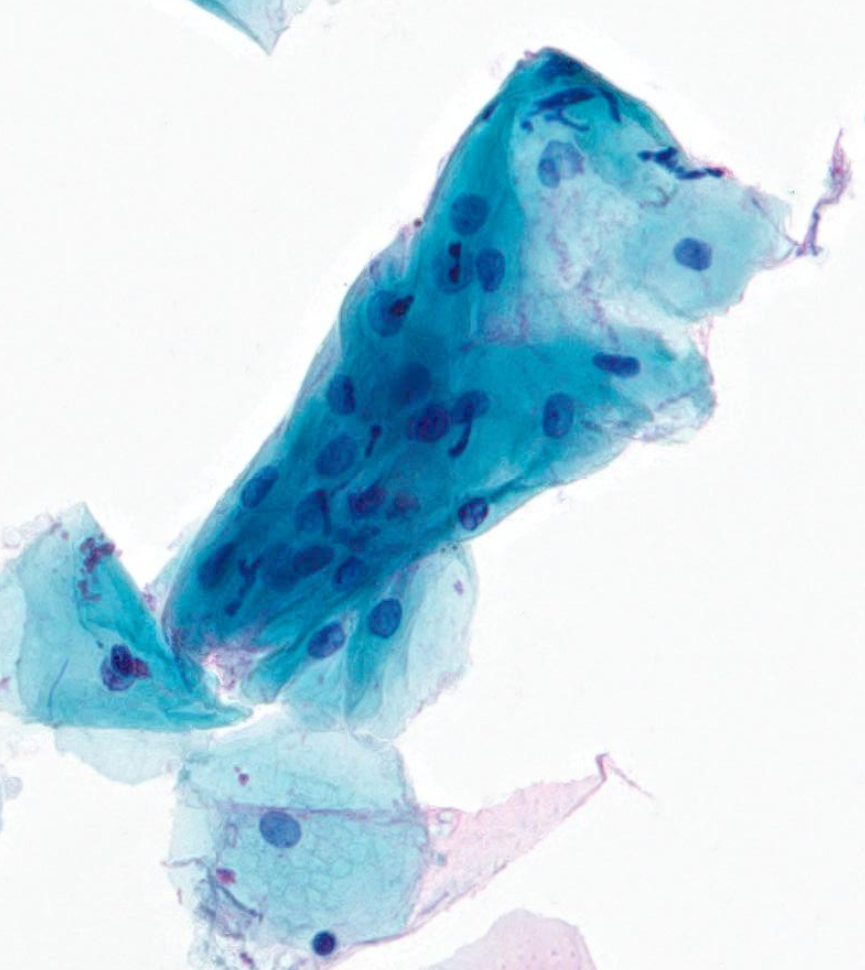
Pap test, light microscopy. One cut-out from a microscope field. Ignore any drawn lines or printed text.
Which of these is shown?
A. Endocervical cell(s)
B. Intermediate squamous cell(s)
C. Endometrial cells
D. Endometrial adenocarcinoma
B. Intermediate squamous cell(s)